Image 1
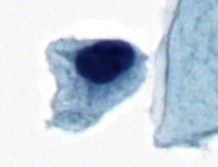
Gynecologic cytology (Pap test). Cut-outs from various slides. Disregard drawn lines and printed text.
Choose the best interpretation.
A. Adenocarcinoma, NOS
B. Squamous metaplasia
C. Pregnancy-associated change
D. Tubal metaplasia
B. Squamous metaplasia
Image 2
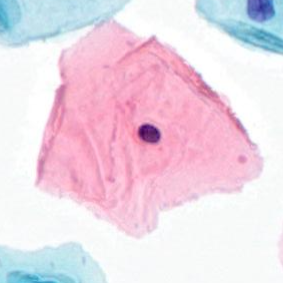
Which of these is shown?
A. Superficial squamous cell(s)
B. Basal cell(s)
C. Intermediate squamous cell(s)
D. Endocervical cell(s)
A. Superficial squamous cell(s)
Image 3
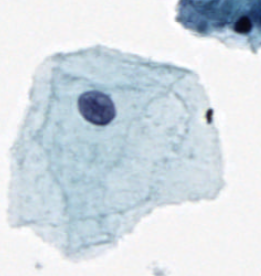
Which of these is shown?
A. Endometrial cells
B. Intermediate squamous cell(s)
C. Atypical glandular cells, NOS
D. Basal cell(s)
B. Intermediate squamous cell(s)